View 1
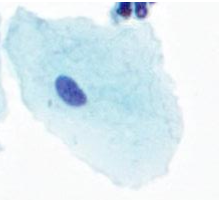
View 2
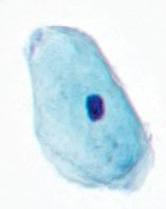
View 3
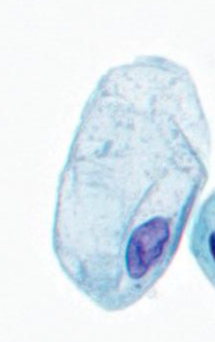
Pap test, light microscopy.
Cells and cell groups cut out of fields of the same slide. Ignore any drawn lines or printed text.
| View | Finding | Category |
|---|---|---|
| 1 | intermediate squamous cell(s) | normal cellular component |
| 2 | intermediate squamous cell(s) | normal cellular component |
| 3 | ASC-US | epithelial cell abnormality, squamous |